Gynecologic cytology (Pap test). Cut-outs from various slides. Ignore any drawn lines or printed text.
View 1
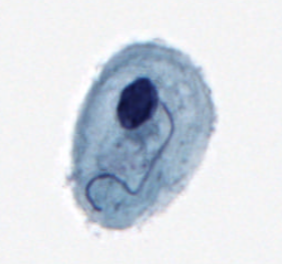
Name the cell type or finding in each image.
The finding here is atypical squamous cells of undetermined significance (ASC-US).
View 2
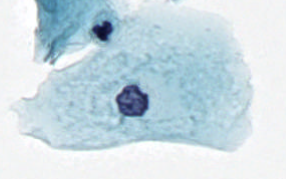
Intermediate squamous cell(s). Category: normal cellular component.
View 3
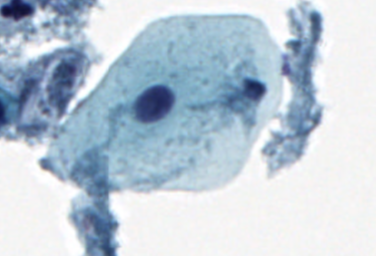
Seen here: intermediate squamous cell(s) (category: normal cellular component).
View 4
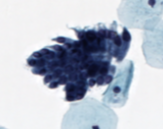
Read as endocervical cell(s).
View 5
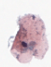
Superficial squamous cell(s).
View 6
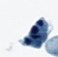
Squamous metaplasia.
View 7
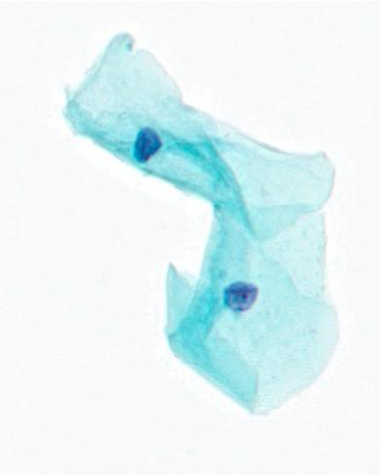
Intermediate squamous cell(s). Category: normal cellular component.
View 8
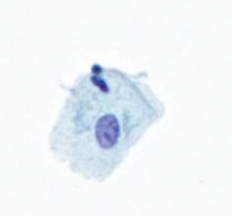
Seen here: intermediate squamous cell(s) (category: normal cellular component).